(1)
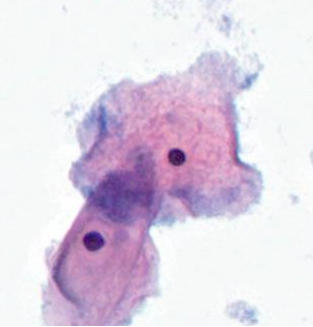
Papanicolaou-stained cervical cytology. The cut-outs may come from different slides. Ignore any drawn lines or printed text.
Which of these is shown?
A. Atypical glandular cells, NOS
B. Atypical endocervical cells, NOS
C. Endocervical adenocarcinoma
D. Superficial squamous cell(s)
D. Superficial squamous cell(s)
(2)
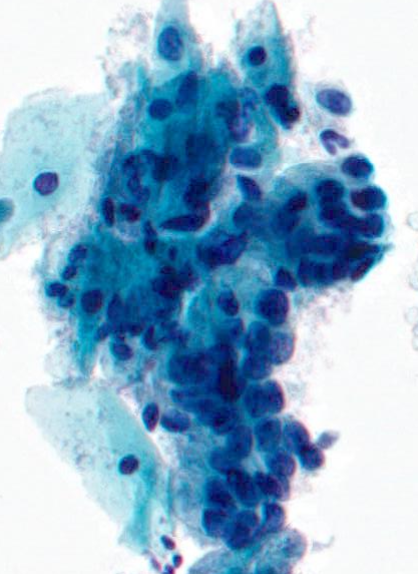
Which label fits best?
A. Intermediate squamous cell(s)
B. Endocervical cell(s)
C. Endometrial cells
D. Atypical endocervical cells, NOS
B. Endocervical cell(s)